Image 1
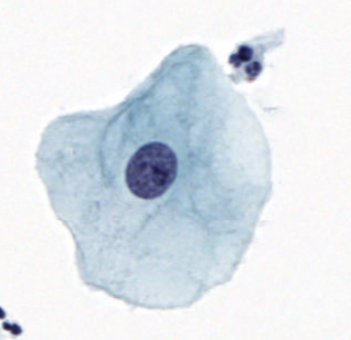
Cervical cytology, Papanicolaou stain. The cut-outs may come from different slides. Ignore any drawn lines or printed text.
This shows intermediate squamous cell(s).
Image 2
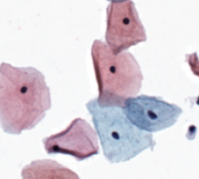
Read as superficial squamous cell(s).
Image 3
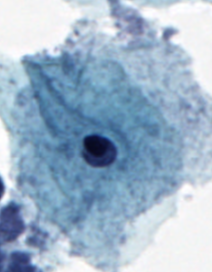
Seen here: shift in flora suggestive of bacterial vaginosis (category: organism).
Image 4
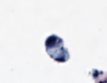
The finding here is ASC-H.
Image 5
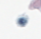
Seen here: Trichomonas vaginalis (category: organism).
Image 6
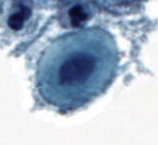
Interpretation: parabasal cell(s).
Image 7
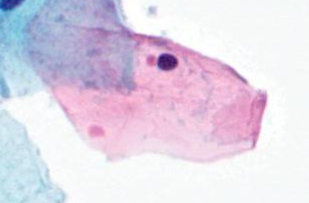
The finding here is superficial squamous cell(s).
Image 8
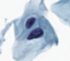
Seen here: ASC-US (category: epithelial cell abnormality, squamous).